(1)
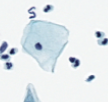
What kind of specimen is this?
Pap test, light microscopy.
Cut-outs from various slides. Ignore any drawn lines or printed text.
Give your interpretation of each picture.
Interpretation: intermediate squamous cell(s).
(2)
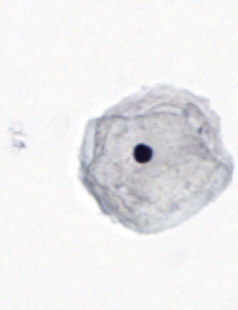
Superficial squamous cell(s).
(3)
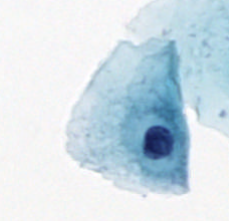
Read as intermediate squamous cell(s).